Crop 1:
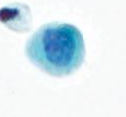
Pap test, light microscopy.
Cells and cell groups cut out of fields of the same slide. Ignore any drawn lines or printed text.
{"finding": "ASC-H", "category": "epithelial cell abnormality, squamous"}
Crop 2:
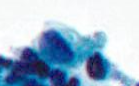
{"finding": "ASC-H", "category": "epithelial cell abnormality, squamous"}
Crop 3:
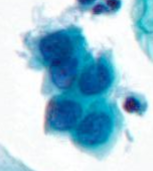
{"finding": "ASC-H", "category": "epithelial cell abnormality, squamous"}
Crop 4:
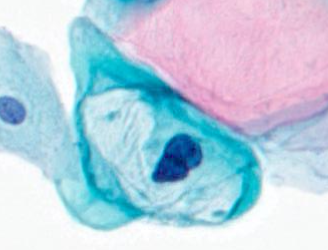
{"finding": "LSIL", "category": "epithelial cell abnormality, squamous"}